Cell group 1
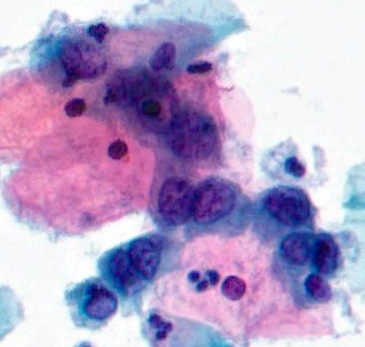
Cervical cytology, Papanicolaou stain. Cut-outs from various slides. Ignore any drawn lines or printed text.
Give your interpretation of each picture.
Atypical squamous cells, cannot exclude HSIL (ASC-H). Category: epithelial cell abnormality, squamous.
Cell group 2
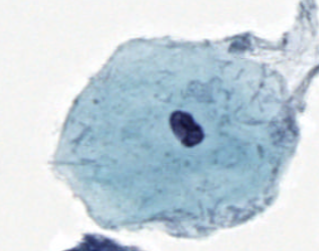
Interpretation: intermediate squamous cell(s).
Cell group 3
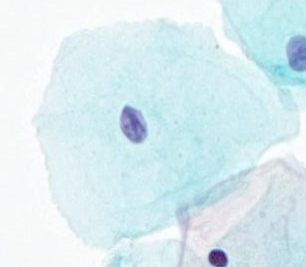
Seen here: intermediate squamous cell(s) (category: normal cellular component).